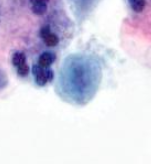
Gynecologic cytology (Pap test).
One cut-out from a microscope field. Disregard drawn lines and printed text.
Read as Trichomonas vaginalis.